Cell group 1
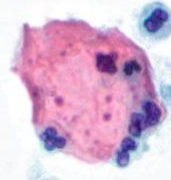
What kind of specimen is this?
Cervical Pap test under the microscope.
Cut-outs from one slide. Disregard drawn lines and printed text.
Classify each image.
Seen here: superficial squamous cell(s) (category: normal cellular component).
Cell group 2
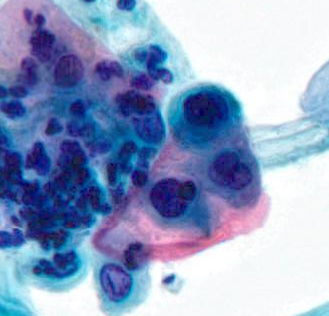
The finding here is HSIL.
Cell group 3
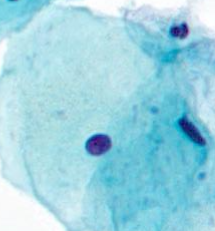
Superficial squamous cell(s).
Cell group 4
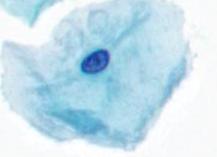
The finding here is intermediate squamous cell(s).
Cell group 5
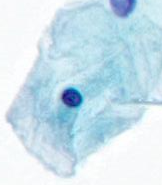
Superficial squamous cell(s).